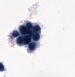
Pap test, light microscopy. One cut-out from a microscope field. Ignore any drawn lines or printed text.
Finding: ASC-H
Category: epithelial cell abnormality, squamous